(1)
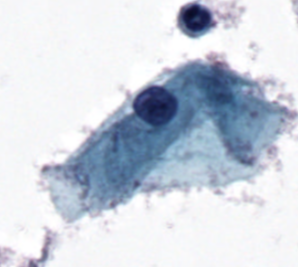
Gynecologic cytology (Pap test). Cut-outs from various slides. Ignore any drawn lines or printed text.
Read as intermediate squamous cell(s).
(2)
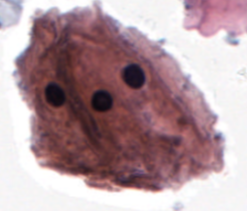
Seen here: superficial squamous cell(s) (category: normal cellular component).
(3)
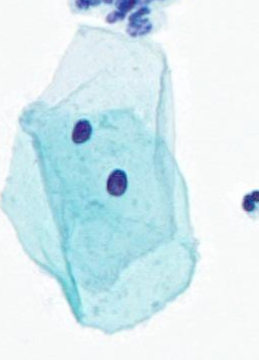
Read as superficial squamous cell(s).
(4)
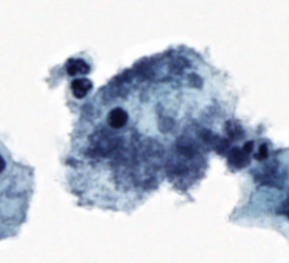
Gardnerella vaginalis (shift in flora suggestive of bacterial vaginosis).
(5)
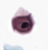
Read as ASC-US.
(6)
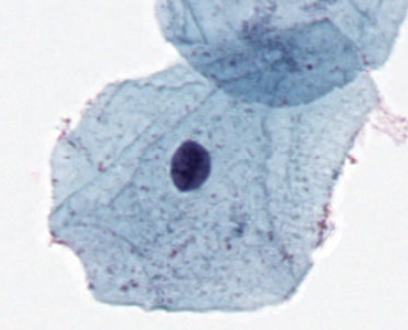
Interpretation: intermediate squamous cell(s).
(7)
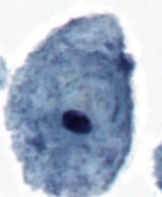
The finding here is intermediate squamous cell(s).
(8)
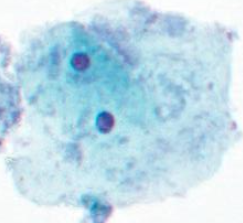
Interpretation: superficial squamous cell(s).